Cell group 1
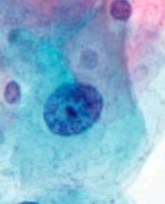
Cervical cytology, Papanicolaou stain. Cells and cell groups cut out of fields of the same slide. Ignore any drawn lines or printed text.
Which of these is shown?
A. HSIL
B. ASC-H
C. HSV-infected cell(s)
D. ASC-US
D. ASC-US
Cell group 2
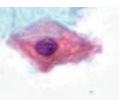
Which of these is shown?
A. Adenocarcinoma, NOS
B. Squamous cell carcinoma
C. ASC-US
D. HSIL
C. ASC-US
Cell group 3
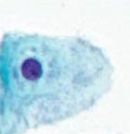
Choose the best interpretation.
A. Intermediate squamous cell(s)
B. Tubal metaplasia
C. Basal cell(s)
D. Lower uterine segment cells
A. Intermediate squamous cell(s)